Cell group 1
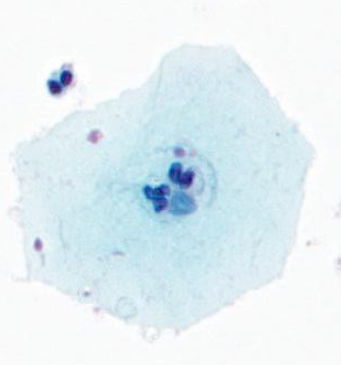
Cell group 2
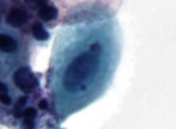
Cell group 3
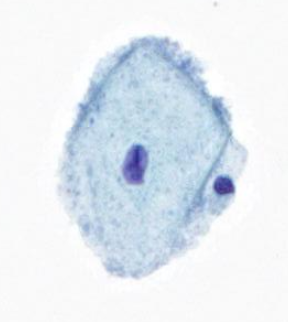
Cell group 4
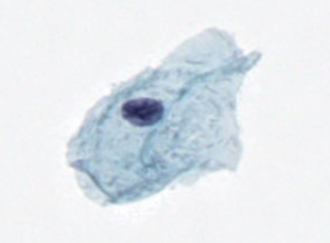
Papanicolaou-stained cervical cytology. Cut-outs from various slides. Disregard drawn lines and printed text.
Cell group 1: superficial squamous cell(s)
Cell group 2: squamous metaplasia
Cell group 3: intermediate squamous cell(s)
Cell group 4: intermediate squamous cell(s)